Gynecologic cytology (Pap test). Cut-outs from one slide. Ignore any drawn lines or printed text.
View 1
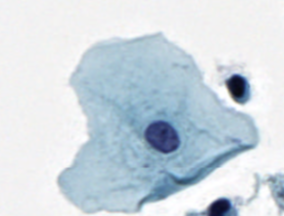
Read as intermediate squamous cell(s).
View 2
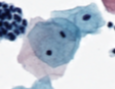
Read as superficial squamous cell(s).
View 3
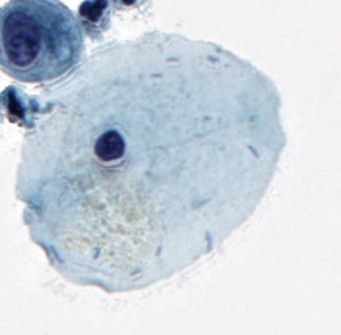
Interpretation: superficial squamous cell(s).